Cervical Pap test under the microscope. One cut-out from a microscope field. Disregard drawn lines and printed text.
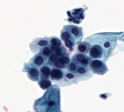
High-grade squamous intraepithelial lesion (HSIL). Category: epithelial cell abnormality, squamous.